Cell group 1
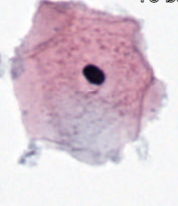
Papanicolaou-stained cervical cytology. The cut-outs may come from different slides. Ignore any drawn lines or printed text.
Read as superficial squamous cell(s).
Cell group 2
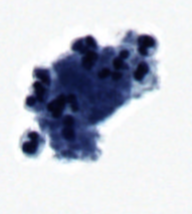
Interpretation: neutrophil(s).
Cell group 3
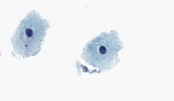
The finding here is intermediate squamous cell(s).